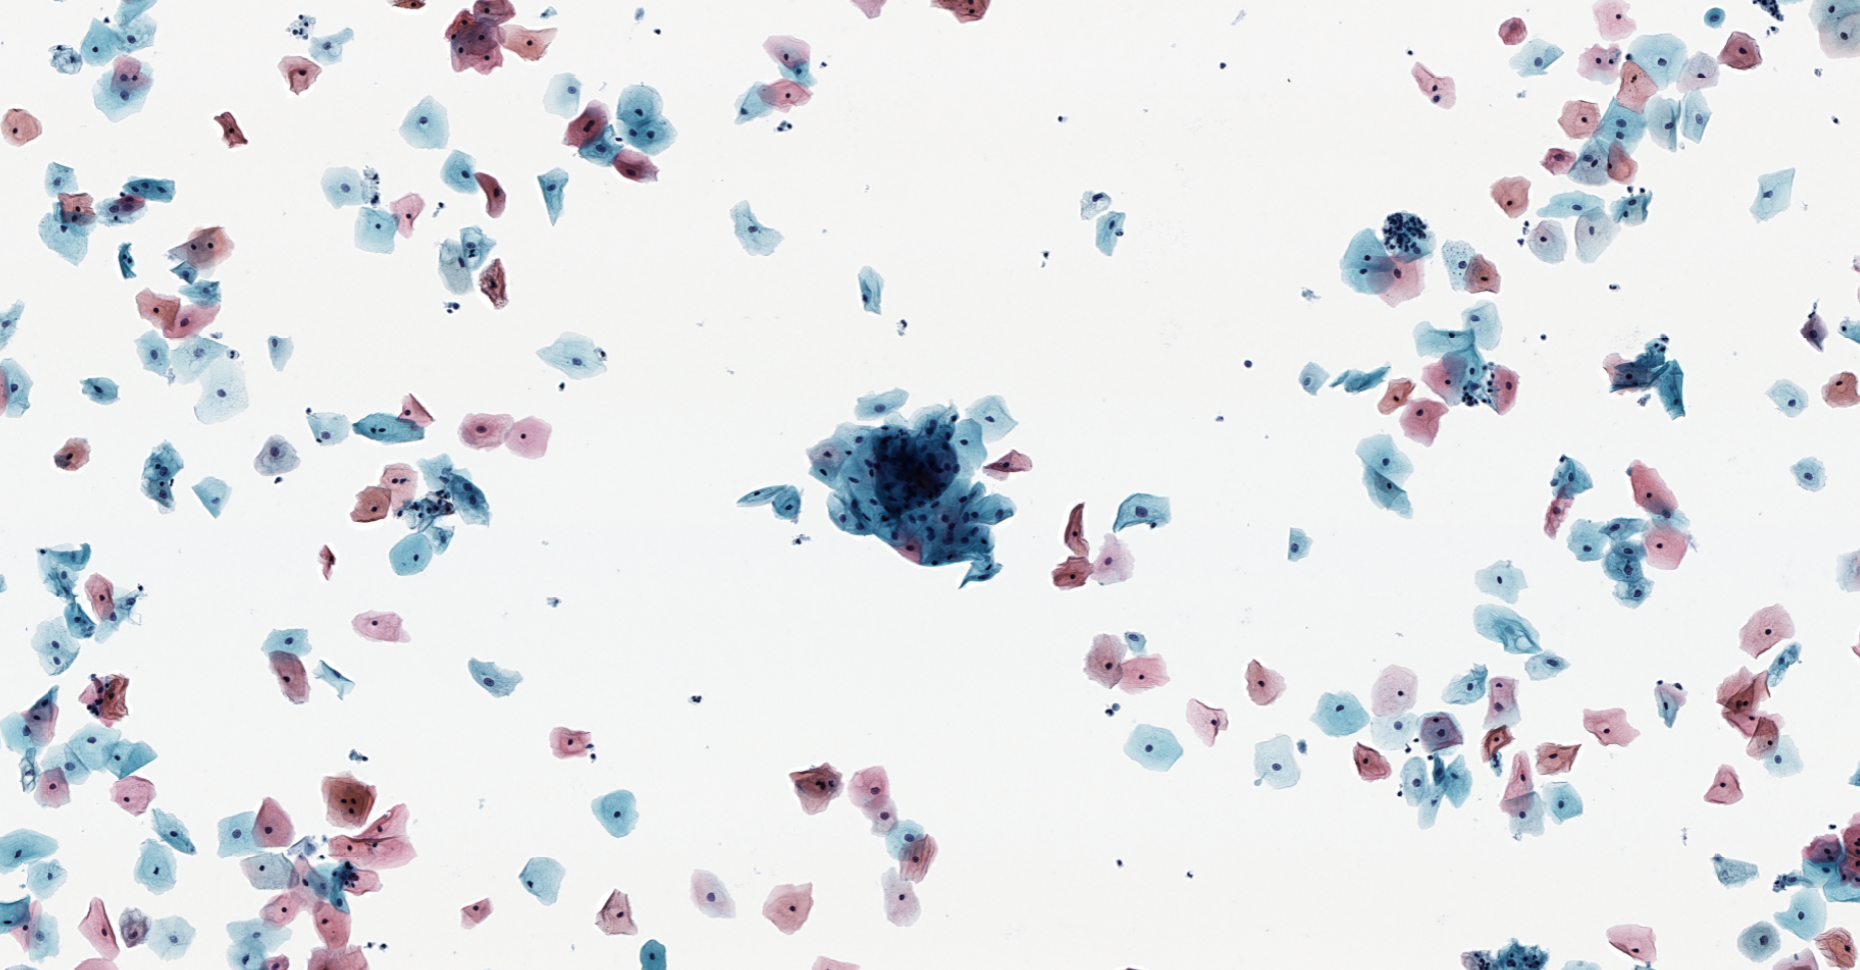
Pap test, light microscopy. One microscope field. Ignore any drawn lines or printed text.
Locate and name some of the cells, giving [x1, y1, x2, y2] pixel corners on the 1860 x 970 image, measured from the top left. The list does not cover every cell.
Intermediate squamous cell(s) at [789, 384, 1066, 606]